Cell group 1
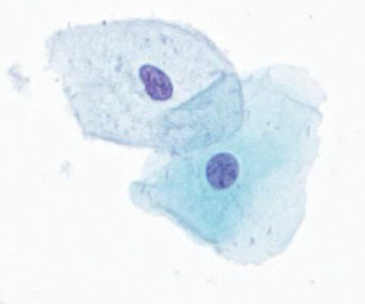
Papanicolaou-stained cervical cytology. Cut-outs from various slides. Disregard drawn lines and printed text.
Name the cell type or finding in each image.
Interpretation: intermediate squamous cell(s).
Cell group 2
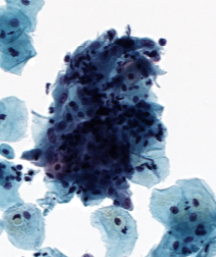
The finding here is HSIL.
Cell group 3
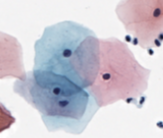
Read as intermediate squamous cell(s).
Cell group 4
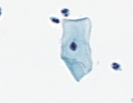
Intermediate squamous cell(s).
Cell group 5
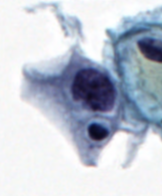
LSIL. Category: epithelial cell abnormality, squamous.
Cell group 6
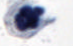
Read as neutrophil(s).
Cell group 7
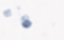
Trichomonas vaginalis. Category: organism.
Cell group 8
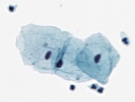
Seen here: intermediate squamous cell(s) (category: normal cellular component).